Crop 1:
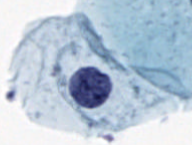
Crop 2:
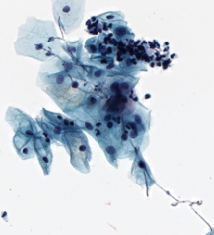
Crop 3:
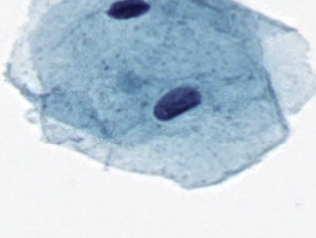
Cervical cytology, Papanicolaou stain.
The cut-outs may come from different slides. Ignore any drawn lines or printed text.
Crop 1: atypical squamous cells of undetermined significance (ASC-US)
Crop 2: Candida spp.
Crop 3: intermediate squamous cell(s)